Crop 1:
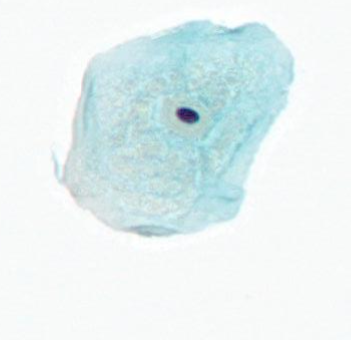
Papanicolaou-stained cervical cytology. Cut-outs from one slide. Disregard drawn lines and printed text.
Superficial squamous cell(s). Category: normal cellular component.
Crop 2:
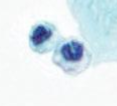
Interpretation: neutrophil(s).